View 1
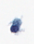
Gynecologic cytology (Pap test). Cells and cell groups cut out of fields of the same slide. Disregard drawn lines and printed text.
Read as ASC-H.
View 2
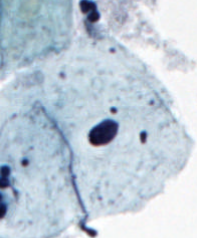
Interpretation: superficial squamous cell(s).